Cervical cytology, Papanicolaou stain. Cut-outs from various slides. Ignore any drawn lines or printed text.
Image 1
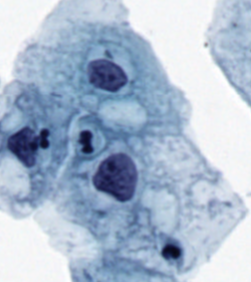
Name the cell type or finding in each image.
Intermediate squamous cell(s).
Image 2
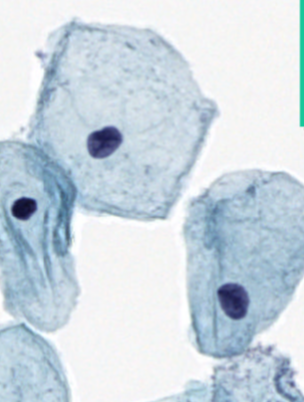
Read as intermediate squamous cell(s).
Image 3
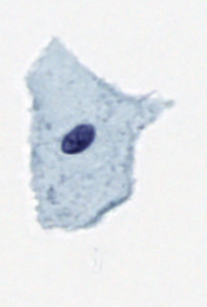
The finding here is superficial squamous cell(s).
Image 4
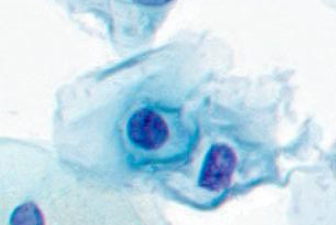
Interpretation: ASC-US.
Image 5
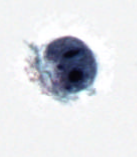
Atypical squamous cells, cannot exclude HSIL (ASC-H).
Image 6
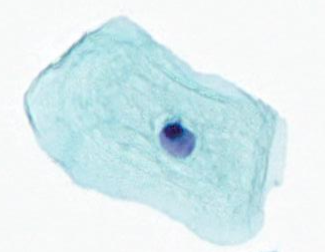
Interpretation: intermediate squamous cell(s).